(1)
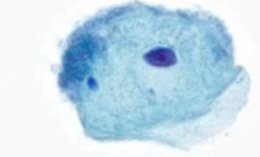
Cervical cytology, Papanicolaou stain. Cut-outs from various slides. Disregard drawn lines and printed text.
Intermediate squamous cell(s).
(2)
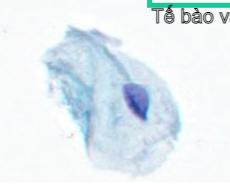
The finding here is intermediate squamous cell(s).
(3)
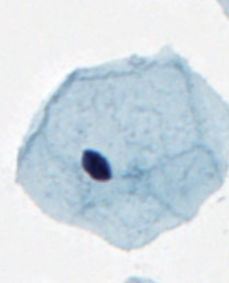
Superficial squamous cell(s).